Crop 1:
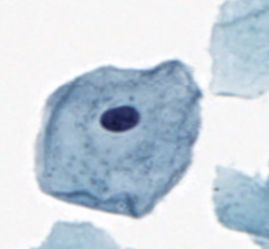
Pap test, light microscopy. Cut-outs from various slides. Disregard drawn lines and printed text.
Finding: intermediate squamous cell(s)
Category: normal cellular component
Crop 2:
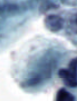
Finding: Trichomonas vaginalis
Category: organism
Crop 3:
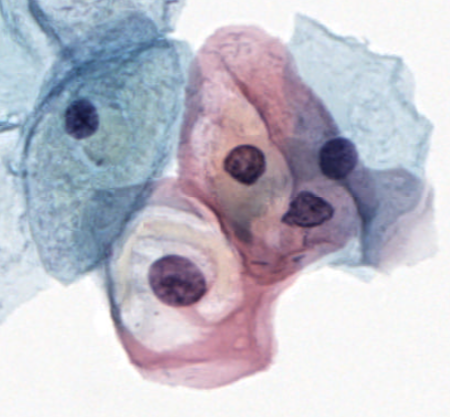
Finding: LSIL
Category: epithelial cell abnormality, squamous
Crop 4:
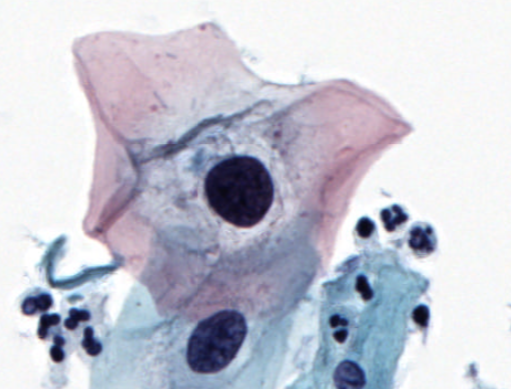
Finding: LSIL
Category: epithelial cell abnormality, squamous